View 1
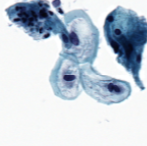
Cervical cytology, Papanicolaou stain.
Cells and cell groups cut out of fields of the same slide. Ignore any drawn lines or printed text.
Finding: intermediate squamous cell(s)
Category: normal cellular component
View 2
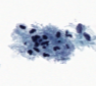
Finding: neutrophil(s)
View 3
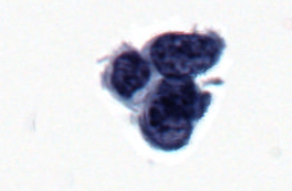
Finding: adenocarcinoma, NOS
Category: epithelial cell abnormality, glandular
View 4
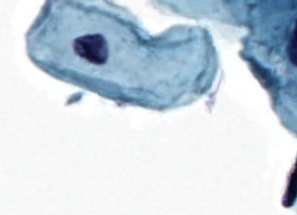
Finding: intermediate squamous cell(s)
Category: normal cellular component
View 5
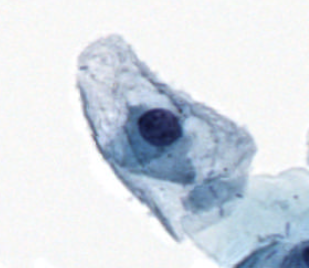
Finding: intermediate squamous cell(s)
Category: normal cellular component